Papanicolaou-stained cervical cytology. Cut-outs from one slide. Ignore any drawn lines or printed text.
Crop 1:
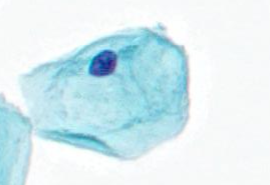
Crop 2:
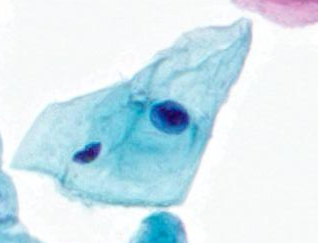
Crop 1: intermediate squamous cell(s)
Crop 2: intermediate squamous cell(s)